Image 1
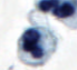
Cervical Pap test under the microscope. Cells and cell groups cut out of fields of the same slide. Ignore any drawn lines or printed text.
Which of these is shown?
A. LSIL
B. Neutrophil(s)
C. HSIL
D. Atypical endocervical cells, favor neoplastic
B. Neutrophil(s)
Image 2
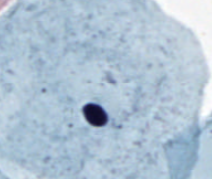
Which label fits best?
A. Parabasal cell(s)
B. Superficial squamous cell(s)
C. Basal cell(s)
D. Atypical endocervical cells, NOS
B. Superficial squamous cell(s)